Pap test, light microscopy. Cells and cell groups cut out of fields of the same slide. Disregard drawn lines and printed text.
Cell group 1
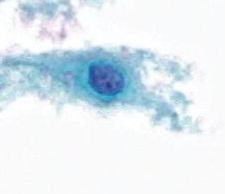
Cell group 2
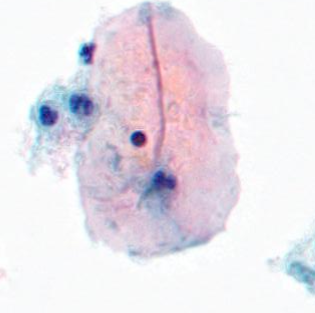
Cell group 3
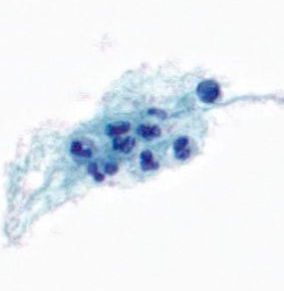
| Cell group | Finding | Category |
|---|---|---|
| 1 | squamous metaplasia | non-neoplastic finding |
| 2 | superficial squamous cell(s) | normal cellular component |
| 3 | neutrophil(s) | - |